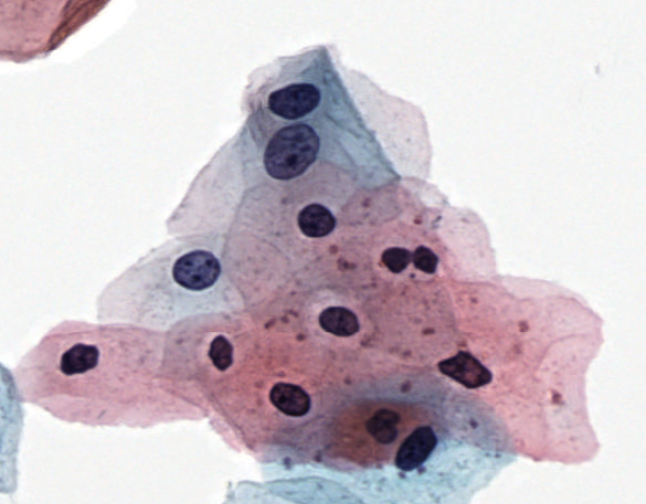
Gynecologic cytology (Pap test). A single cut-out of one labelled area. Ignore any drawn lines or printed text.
This shows atypical squamous cells of undetermined significance (ASC-US).